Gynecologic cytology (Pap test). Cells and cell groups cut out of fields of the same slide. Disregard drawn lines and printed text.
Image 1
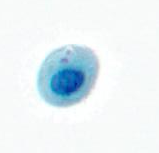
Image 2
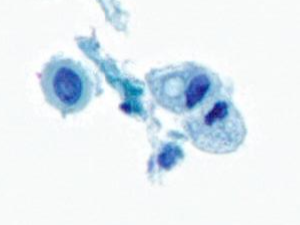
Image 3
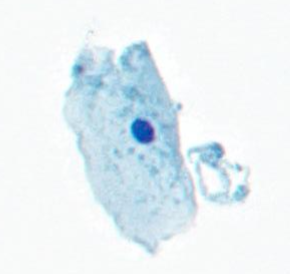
Image 1: parabasal cell(s)
Image 2: parabasal cell(s)
Image 3: intermediate squamous cell(s)